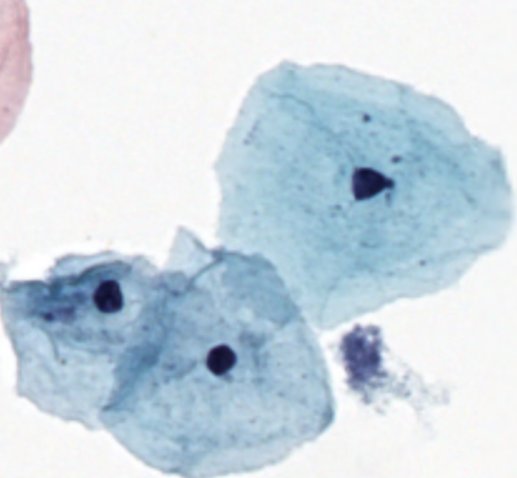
Cervical Pap test under the microscope.
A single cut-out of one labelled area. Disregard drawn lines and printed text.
{"finding": "intermediate squamous cell(s)", "category": "normal cellular component"}